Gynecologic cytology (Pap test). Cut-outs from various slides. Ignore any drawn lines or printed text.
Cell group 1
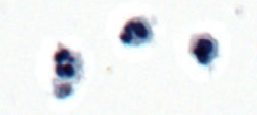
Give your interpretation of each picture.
The finding here is neutrophil(s).
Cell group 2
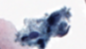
Endocervical glandular cell(s).
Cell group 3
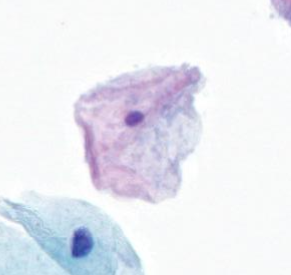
Read as superficial squamous cell(s).
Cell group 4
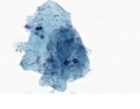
Gardnerella vaginalis (shift in flora suggestive of bacterial vaginosis).
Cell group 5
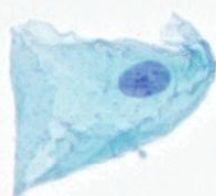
Interpretation: intermediate squamous cell(s).
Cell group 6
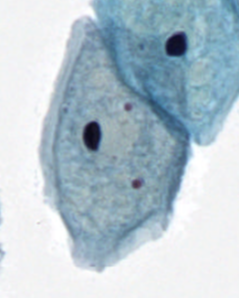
The finding here is superficial squamous cell(s).
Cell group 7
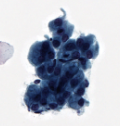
Endocervical glandular cell(s). Category: normal cellular component.
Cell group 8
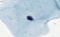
Superficial squamous cell(s).